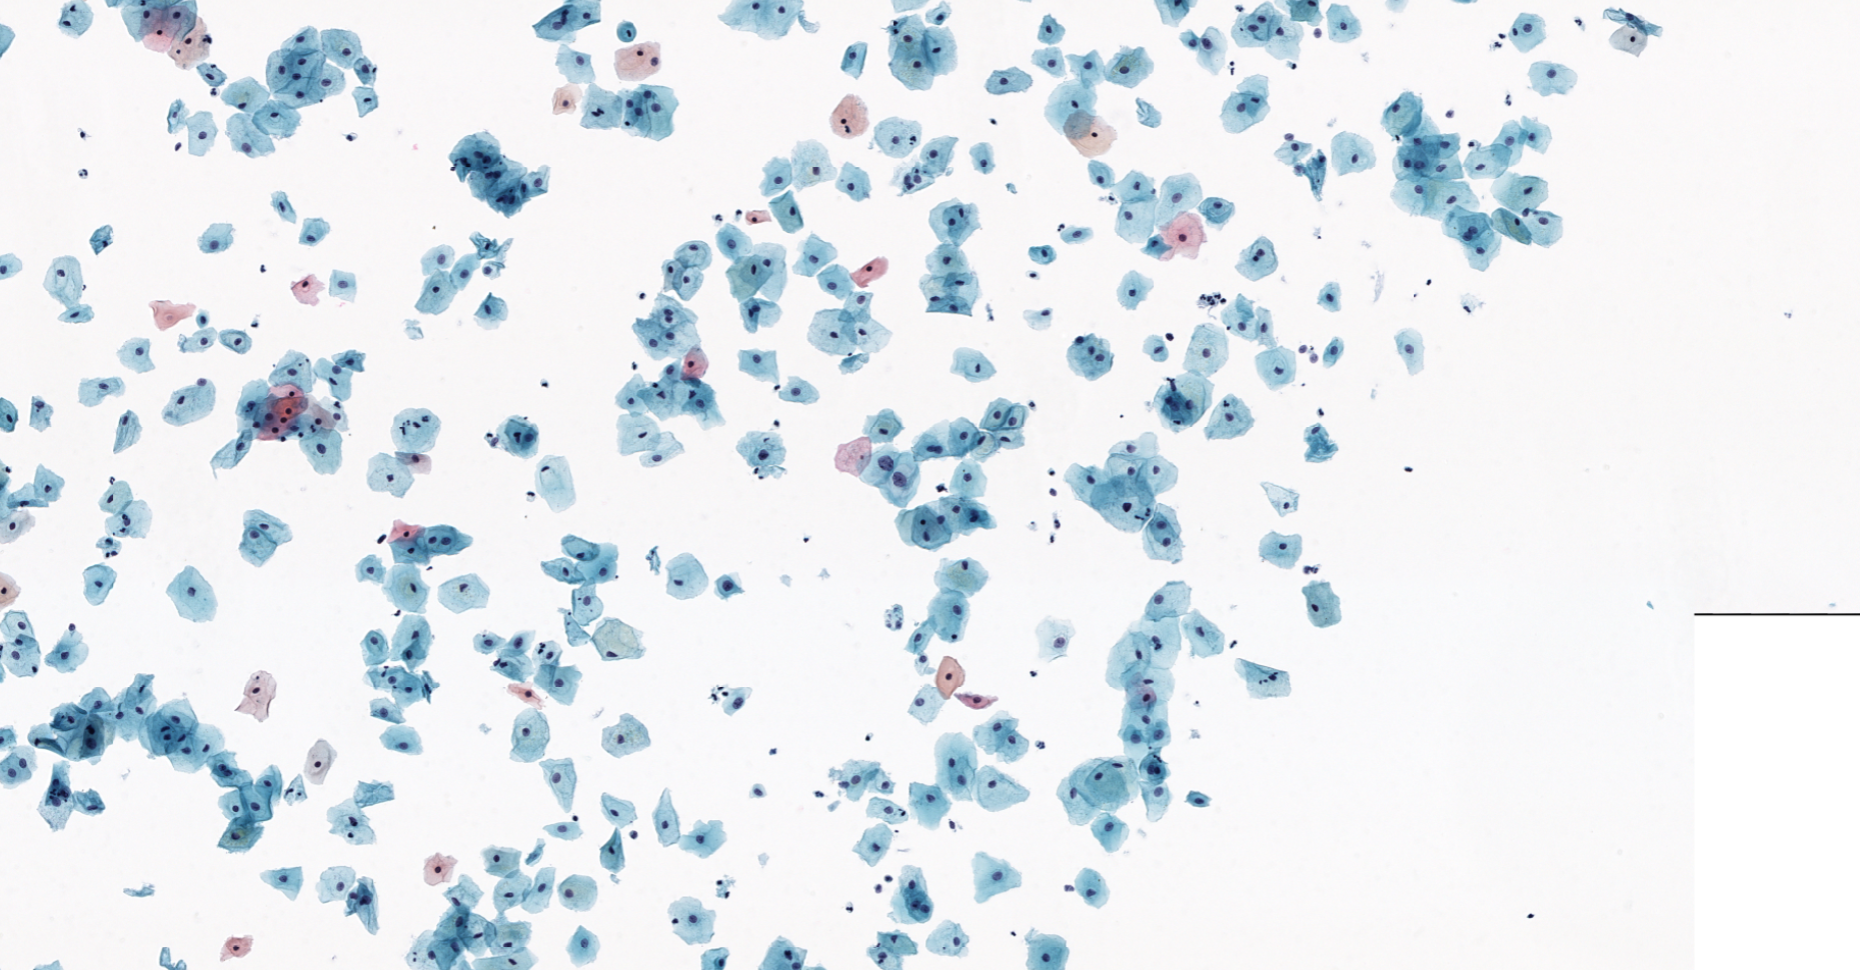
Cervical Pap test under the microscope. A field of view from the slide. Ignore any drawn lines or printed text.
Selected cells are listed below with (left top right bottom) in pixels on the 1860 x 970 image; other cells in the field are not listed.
1. ASC-US: (705 555 758 608)
2. Low-grade squamous intraepithelial lesion (LSIL): (843 423 946 528)